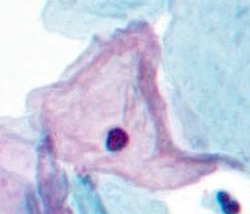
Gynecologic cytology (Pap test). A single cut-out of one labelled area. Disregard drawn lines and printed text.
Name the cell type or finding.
The finding here is superficial squamous cell(s).